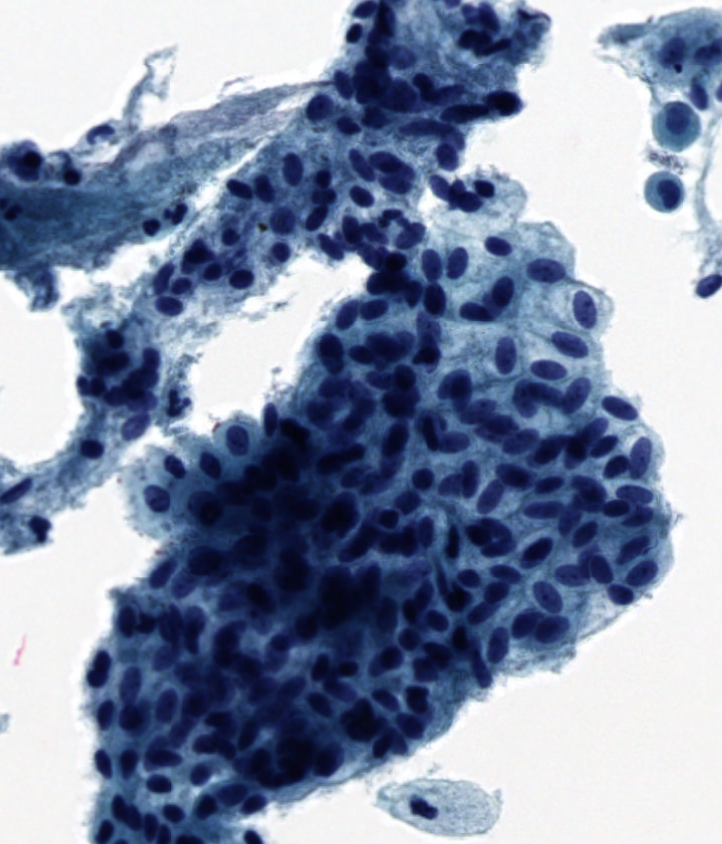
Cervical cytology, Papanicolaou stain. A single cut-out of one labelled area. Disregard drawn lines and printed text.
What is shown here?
Read as parabasal cell(s).